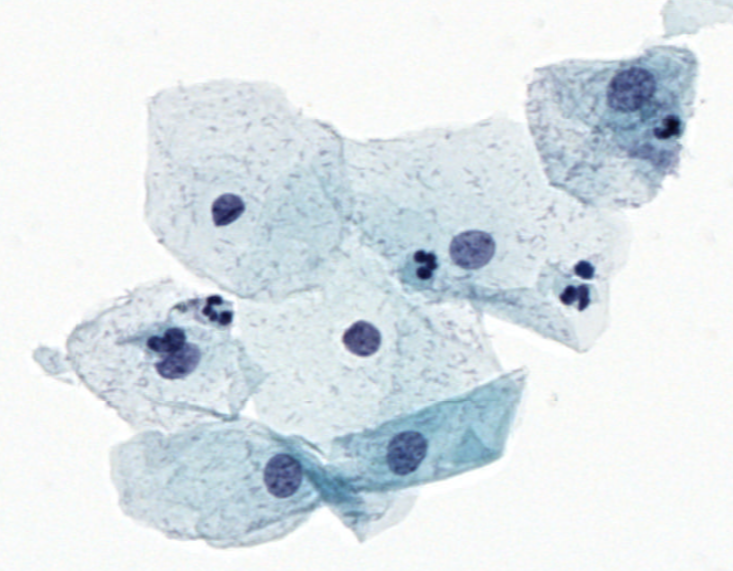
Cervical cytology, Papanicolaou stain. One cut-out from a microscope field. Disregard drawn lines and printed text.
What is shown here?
Intermediate squamous cell(s).